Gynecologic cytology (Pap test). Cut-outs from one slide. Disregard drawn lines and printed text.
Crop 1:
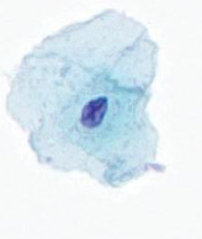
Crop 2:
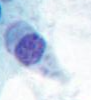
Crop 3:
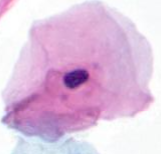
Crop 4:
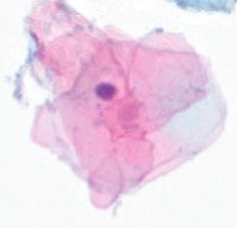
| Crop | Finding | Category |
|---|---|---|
| 1 | intermediate squamous cell(s) | normal cellular component |
| 2 | endocervical glandular cell(s) | normal cellular component |
| 3 | superficial squamous cell(s) | normal cellular component |
| 4 | superficial squamous cell(s) | normal cellular component |